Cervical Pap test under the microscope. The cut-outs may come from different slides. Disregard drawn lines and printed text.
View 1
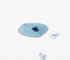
Seen here: parabasal cell(s) (category: normal cellular component).
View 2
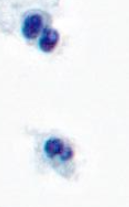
The finding here is polymorphonuclear neutrophil(s).
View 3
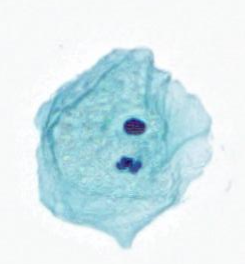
Superficial squamous cell(s). Category: normal cellular component.